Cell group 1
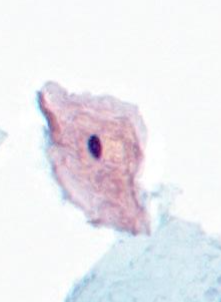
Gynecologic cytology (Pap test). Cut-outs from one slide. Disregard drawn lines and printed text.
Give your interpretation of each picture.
Superficial squamous cell(s).
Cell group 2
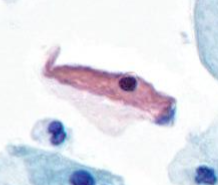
This shows superficial squamous cell(s).
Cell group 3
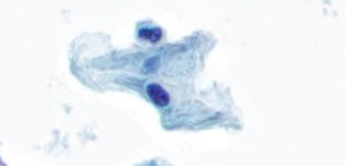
Superficial squamous cell(s). Category: normal cellular component.
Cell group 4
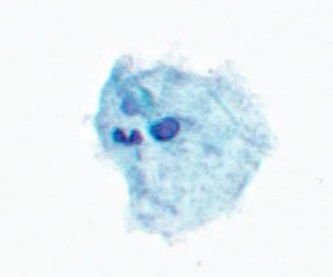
The finding here is shift in flora suggestive of bacterial vaginosis.